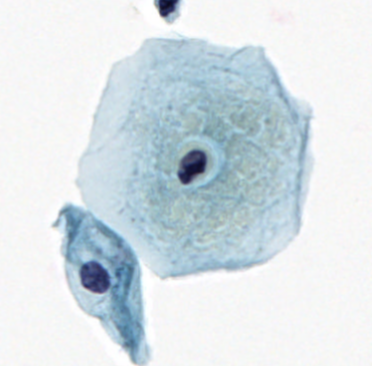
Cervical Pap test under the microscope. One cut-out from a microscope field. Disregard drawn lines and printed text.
Finding: intermediate squamous cell(s)
Category: normal cellular component